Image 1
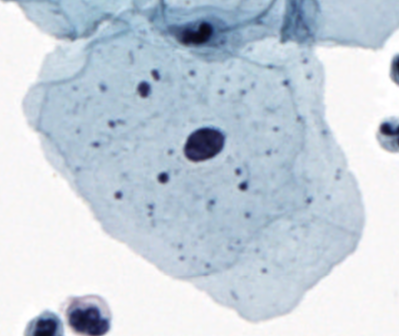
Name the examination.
Papanicolaou-stained cervical cytology.
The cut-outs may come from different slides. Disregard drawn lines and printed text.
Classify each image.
The finding here is superficial squamous cell(s).
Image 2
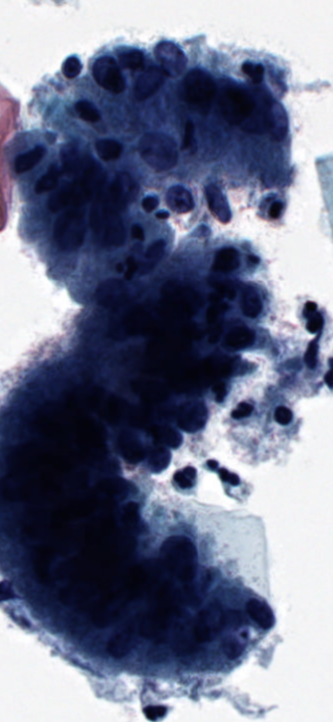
Endocervical cell(s).
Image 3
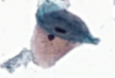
Superficial squamous cell(s).
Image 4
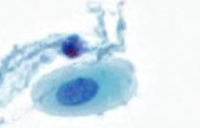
Parabasal cell(s). Category: normal cellular component.
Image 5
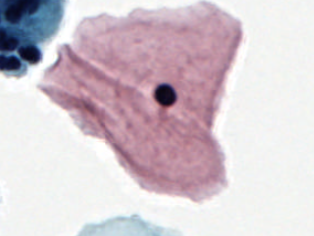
Interpretation: superficial squamous cell(s).